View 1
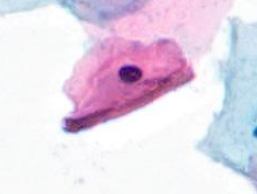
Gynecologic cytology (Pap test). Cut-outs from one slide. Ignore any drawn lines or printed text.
{"finding": "superficial squamous cell(s)", "category": "normal cellular component"}
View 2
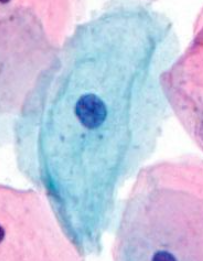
{"finding": "intermediate squamous cell(s)", "category": "normal cellular component"}
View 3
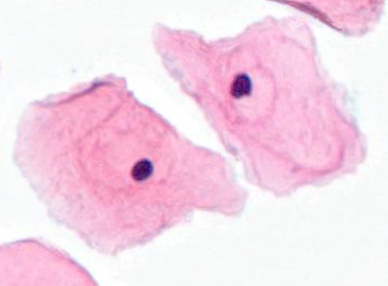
{"finding": "superficial squamous cell(s)", "category": "normal cellular component"}